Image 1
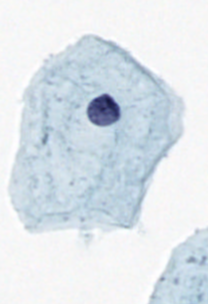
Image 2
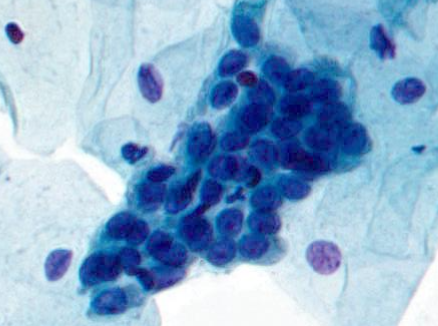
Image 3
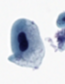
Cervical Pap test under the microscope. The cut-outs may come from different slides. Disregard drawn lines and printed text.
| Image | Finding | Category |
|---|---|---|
| 1 | intermediate squamous cell(s) | normal cellular component |
| 2 | endocervical glandular cell(s) | normal cellular component |
| 3 | HSIL | epithelial cell abnormality, squamous |